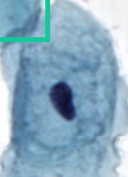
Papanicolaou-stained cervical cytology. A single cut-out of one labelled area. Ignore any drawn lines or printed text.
Seen here: intermediate squamous cell(s) (category: normal cellular component).